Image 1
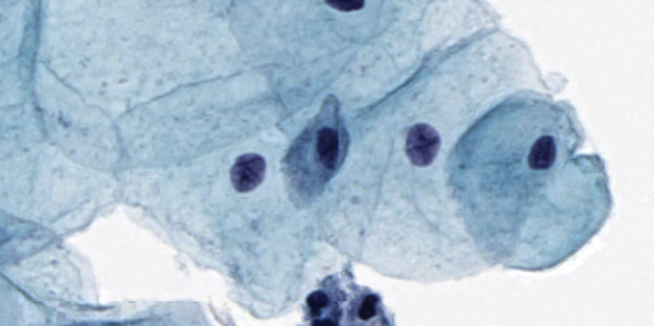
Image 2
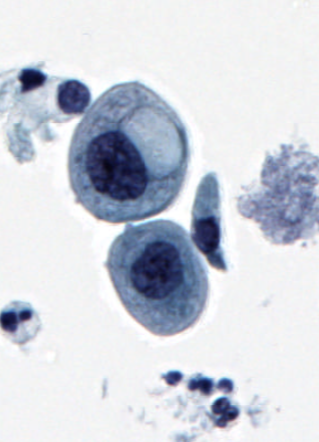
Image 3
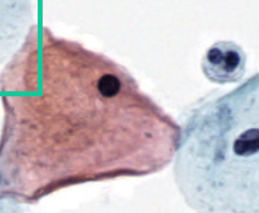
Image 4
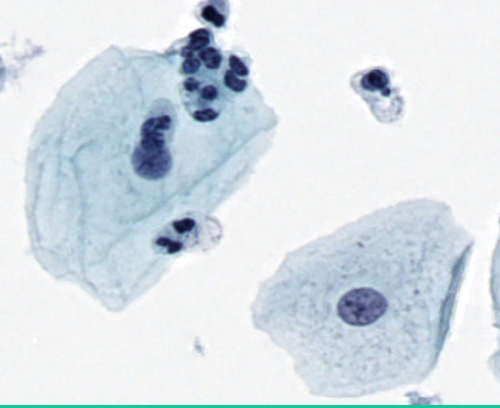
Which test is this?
Papanicolaou-stained cervical cytology.
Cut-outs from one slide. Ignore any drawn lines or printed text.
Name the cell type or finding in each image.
Image 1: intermediate squamous cell(s)
Image 2: squamous metaplasia
Image 3: superficial squamous cell(s)
Image 4: intermediate squamous cell(s)